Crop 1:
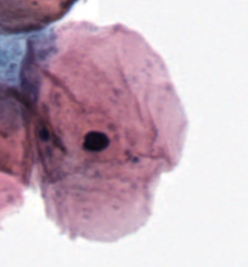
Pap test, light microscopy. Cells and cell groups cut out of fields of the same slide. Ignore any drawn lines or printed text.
{"finding": "superficial squamous cell(s)", "category": "normal cellular component"}
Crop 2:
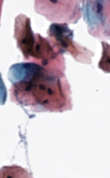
{"finding": "Candida spp.", "category": "organism"}
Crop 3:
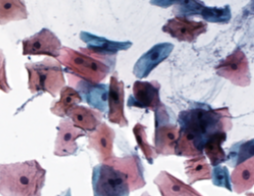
{"finding": "Candida spp.", "category": "organism"}
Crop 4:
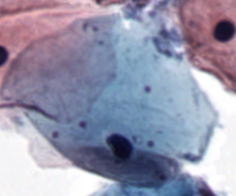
{"finding": "superficial squamous cell(s)", "category": "normal cellular component"}
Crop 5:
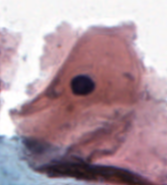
{"finding": "superficial squamous cell(s)", "category": "normal cellular component"}